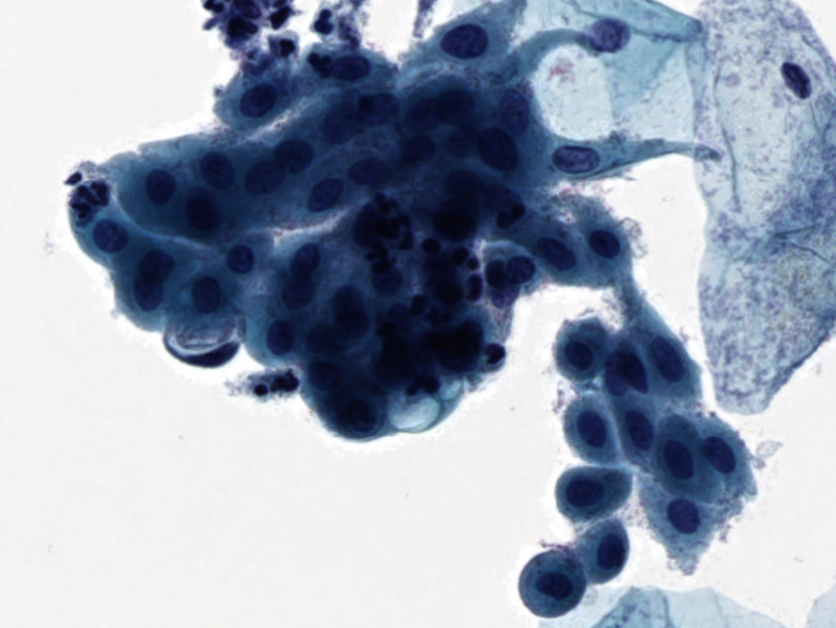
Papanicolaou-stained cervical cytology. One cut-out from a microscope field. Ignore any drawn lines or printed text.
Finding: squamous metaplasia
Category: non-neoplastic finding